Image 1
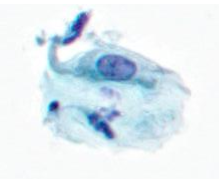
Pap test, light microscopy.
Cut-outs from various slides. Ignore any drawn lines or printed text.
Intermediate squamous cell(s). Category: normal cellular component.
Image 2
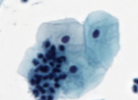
This shows intermediate squamous cell(s).
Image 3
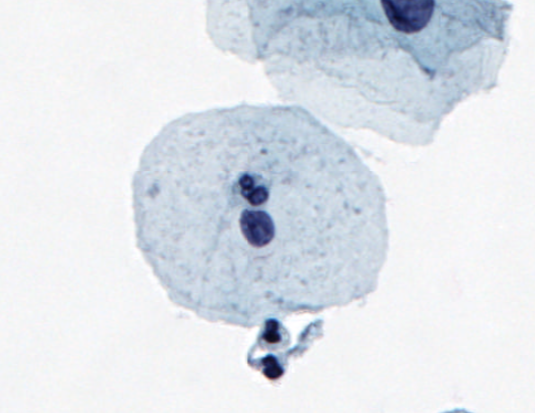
This shows intermediate squamous cell(s).
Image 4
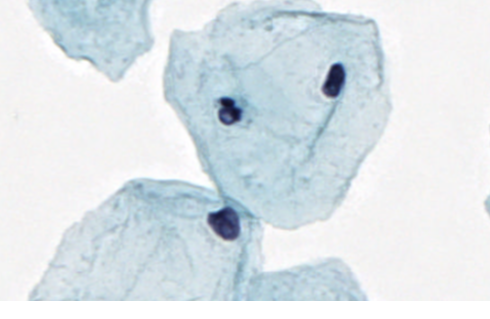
Superficial squamous cell(s).
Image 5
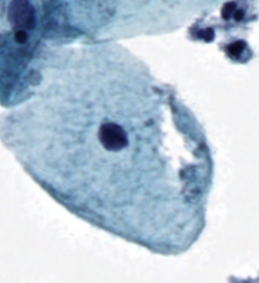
This shows intermediate squamous cell(s).
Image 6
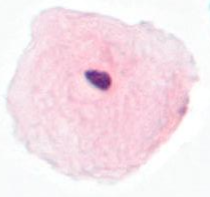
Read as superficial squamous cell(s).